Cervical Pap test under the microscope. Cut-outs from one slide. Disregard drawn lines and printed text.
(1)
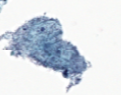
The finding here is Gardnerella vaginalis.
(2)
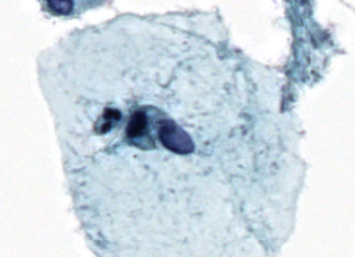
This shows intermediate squamous cell(s).
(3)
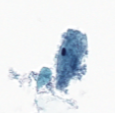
Gardnerella vaginalis. Category: organism.
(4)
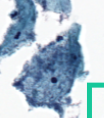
Read as Gardnerella vaginalis.
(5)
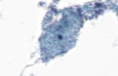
Gardnerella vaginalis. Category: organism.